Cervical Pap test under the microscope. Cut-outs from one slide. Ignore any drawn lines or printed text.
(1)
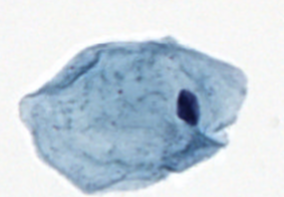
Finding: intermediate squamous cell(s)
Category: normal cellular component
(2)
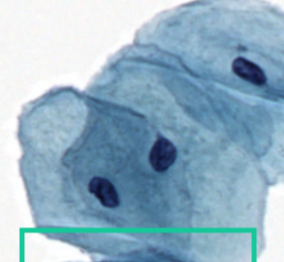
Finding: intermediate squamous cell(s)
Category: normal cellular component
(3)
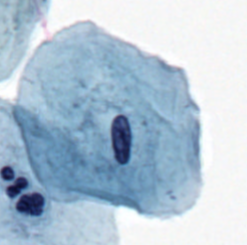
Finding: intermediate squamous cell(s)
Category: normal cellular component
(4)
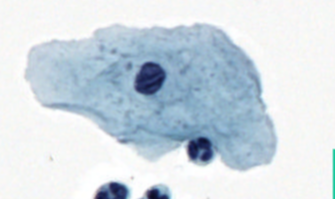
Finding: intermediate squamous cell(s)
Category: normal cellular component
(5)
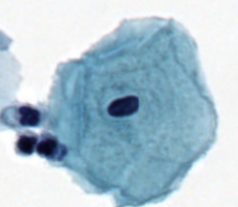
Finding: intermediate squamous cell(s)
Category: normal cellular component